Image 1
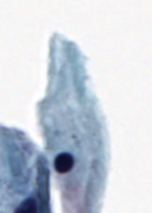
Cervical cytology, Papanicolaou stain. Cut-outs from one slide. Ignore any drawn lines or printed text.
Finding: superficial squamous cell(s)
Category: normal cellular component
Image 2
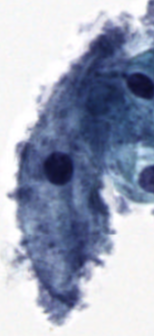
Finding: shift in flora suggestive of bacterial vaginosis
Category: organism
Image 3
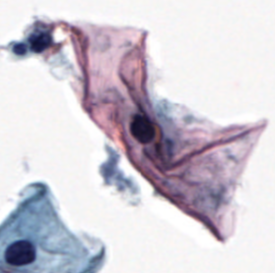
Finding: superficial squamous cell(s)
Category: normal cellular component
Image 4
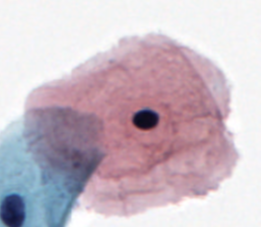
Finding: superficial squamous cell(s)
Category: normal cellular component